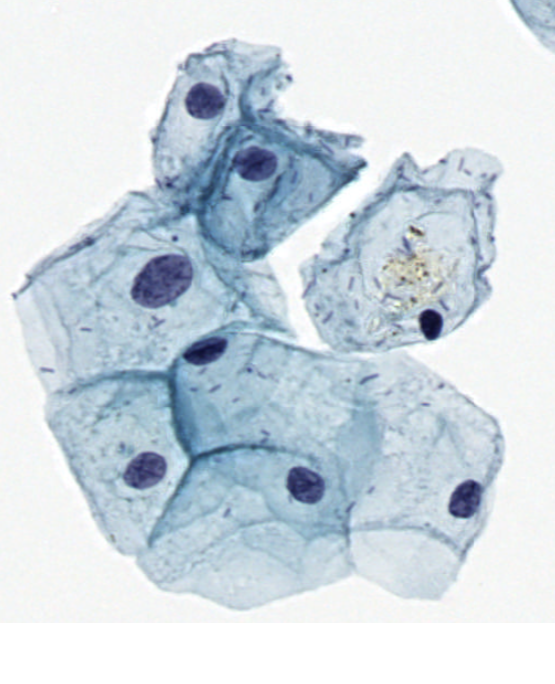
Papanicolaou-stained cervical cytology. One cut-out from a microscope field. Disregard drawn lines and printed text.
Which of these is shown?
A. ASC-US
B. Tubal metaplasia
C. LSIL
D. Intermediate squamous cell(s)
D. Intermediate squamous cell(s)